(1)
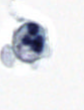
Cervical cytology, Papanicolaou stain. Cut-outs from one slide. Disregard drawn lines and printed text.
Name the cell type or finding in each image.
The finding here is neutrophil(s).
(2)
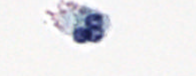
Read as neutrophil(s).
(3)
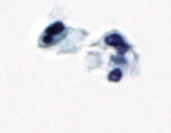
This shows neutrophil(s).
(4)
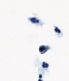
Interpretation: neutrophil(s).
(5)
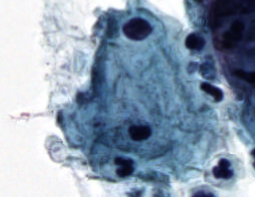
Interpretation: intermediate squamous cell(s).